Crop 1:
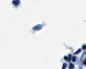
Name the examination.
Cervical cytology, Papanicolaou stain.
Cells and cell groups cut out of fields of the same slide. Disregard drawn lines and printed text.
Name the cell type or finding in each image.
Read as Trichomonas vaginalis.
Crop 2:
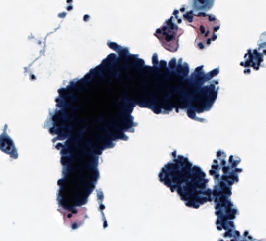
This shows endocervical glandular cell(s).
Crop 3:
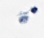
The finding here is Trichomonas vaginalis.
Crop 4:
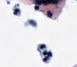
This shows Trichomonas vaginalis.
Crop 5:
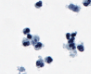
Trichomonas vaginalis.